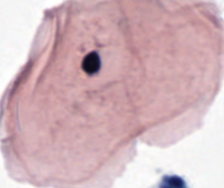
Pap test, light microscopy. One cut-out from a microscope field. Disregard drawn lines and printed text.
Seen here: superficial squamous cell(s) (category: normal cellular component).